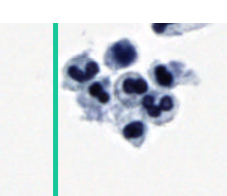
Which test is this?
Cervical cytology, Papanicolaou stain.
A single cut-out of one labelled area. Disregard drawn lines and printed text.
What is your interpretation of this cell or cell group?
This shows neutrophil(s).